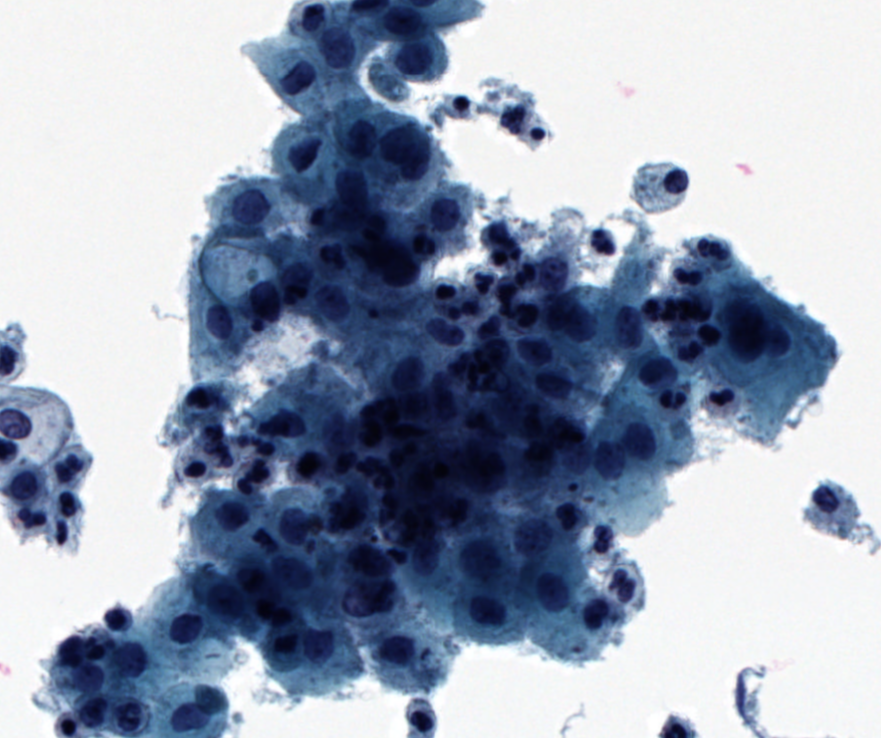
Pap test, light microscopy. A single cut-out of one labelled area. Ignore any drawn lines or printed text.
Finding: squamous metaplasia
Category: non-neoplastic finding